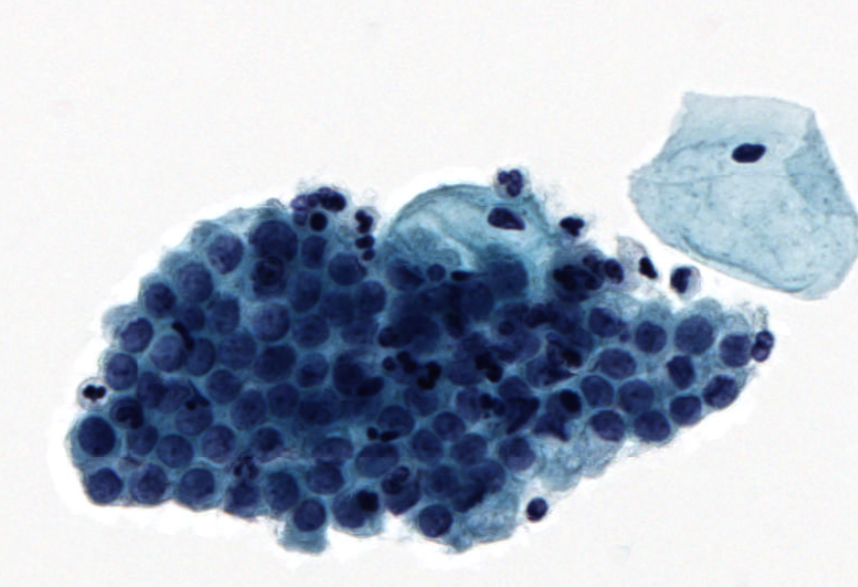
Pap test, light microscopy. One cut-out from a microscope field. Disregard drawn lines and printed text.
Finding: endocervical glandular cell(s)
Category: normal cellular component